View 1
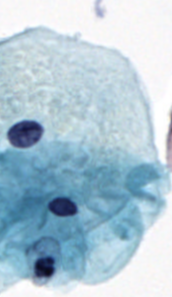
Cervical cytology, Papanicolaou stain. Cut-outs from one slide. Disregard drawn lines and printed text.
The finding here is intermediate squamous cell(s).
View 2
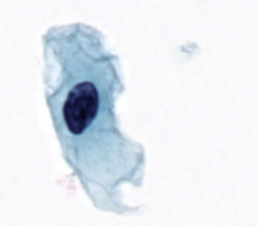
Read as atypical squamous cells of undetermined significance (ASC-US).
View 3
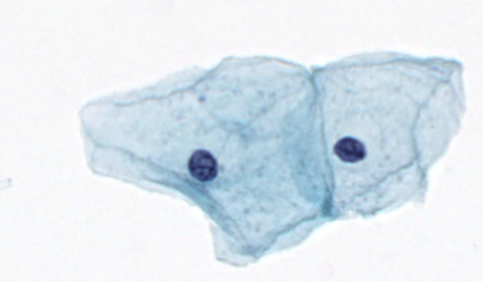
Interpretation: intermediate squamous cell(s).
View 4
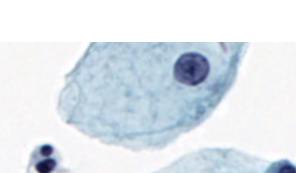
Interpretation: intermediate squamous cell(s).
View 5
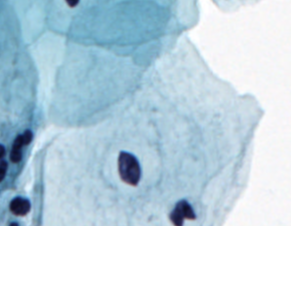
The finding here is intermediate squamous cell(s).